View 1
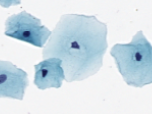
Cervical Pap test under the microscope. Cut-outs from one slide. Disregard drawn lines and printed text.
Finding: intermediate squamous cell(s)
Category: normal cellular component
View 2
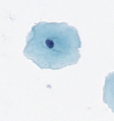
Finding: intermediate squamous cell(s)
Category: normal cellular component
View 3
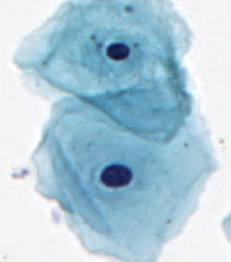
Finding: intermediate squamous cell(s)
Category: normal cellular component
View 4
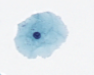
Finding: intermediate squamous cell(s)
Category: normal cellular component